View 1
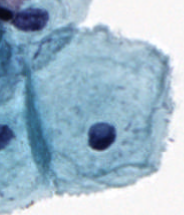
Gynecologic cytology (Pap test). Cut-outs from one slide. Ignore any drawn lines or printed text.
{"finding": "superficial squamous cell(s)", "category": "normal cellular component"}
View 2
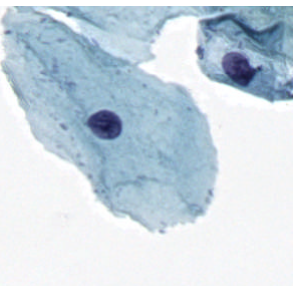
{"finding": "superficial squamous cell(s)", "category": "normal cellular component"}
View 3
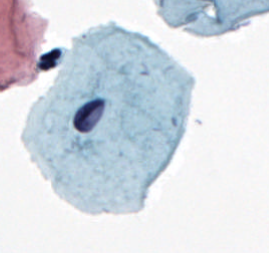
{"finding": "superficial squamous cell(s)", "category": "normal cellular component"}
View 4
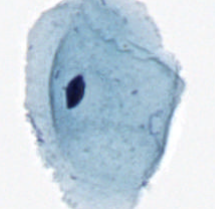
{"finding": "superficial squamous cell(s)", "category": "normal cellular component"}